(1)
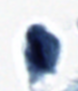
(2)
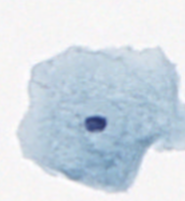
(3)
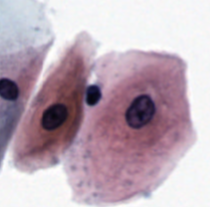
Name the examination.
Cervical Pap test under the microscope.
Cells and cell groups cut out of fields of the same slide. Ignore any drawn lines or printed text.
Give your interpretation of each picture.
Image 1: ASC-US
Image 2: intermediate squamous cell(s)
Image 3: intermediate squamous cell(s)